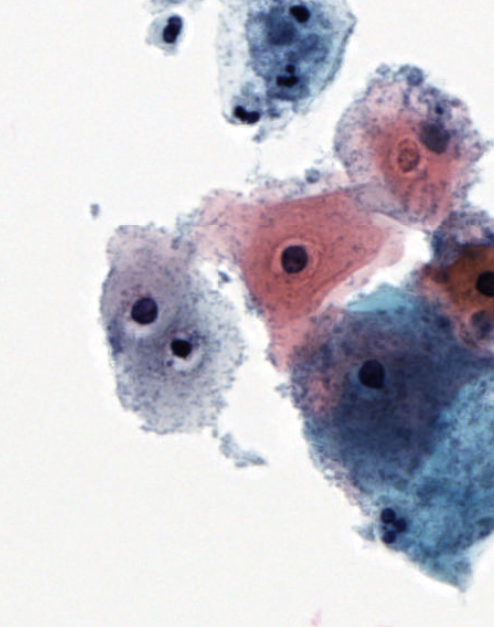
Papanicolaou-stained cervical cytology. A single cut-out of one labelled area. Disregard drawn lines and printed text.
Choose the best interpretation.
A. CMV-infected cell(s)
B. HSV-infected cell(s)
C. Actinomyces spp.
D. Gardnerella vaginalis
D. Gardnerella vaginalis